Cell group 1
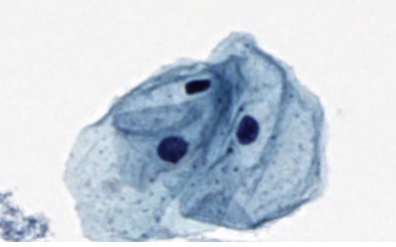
Cervical Pap test under the microscope.
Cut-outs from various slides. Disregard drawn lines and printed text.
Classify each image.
Seen here: superficial squamous cell(s) (category: normal cellular component).
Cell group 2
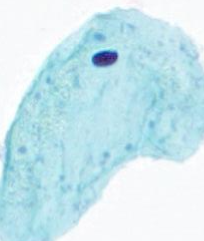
Seen here: superficial squamous cell(s) (category: normal cellular component).
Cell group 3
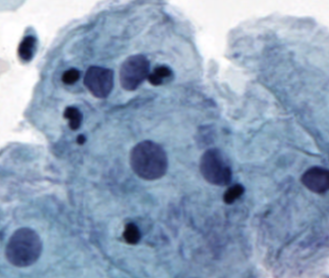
Intermediate squamous cell(s).
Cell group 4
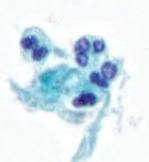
Polymorphonuclear neutrophil(s).
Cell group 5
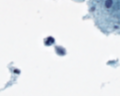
Seen here: Trichomonas vaginalis (category: organism).